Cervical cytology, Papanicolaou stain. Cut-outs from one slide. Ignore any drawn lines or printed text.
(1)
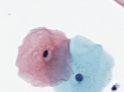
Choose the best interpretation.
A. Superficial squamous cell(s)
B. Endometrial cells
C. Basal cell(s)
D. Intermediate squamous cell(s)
A. Superficial squamous cell(s)
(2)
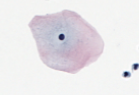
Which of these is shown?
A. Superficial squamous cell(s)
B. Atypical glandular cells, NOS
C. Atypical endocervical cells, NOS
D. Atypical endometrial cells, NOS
A. Superficial squamous cell(s)